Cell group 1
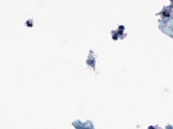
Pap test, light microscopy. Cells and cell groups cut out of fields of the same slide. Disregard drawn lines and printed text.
This shows Trichomonas vaginalis.
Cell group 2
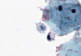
Read as Trichomonas vaginalis.
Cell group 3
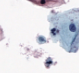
Trichomonas vaginalis. Category: organism.
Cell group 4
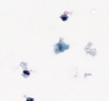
Trichomonas vaginalis.
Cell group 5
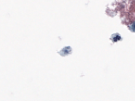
The finding here is Trichomonas vaginalis.
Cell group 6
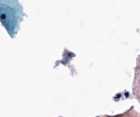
This shows Trichomonas vaginalis.